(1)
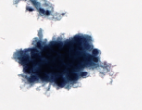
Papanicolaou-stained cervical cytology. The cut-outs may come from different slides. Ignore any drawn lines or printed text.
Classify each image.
The finding here is atypical glandular cells, favor neoplastic (AGC-FN).
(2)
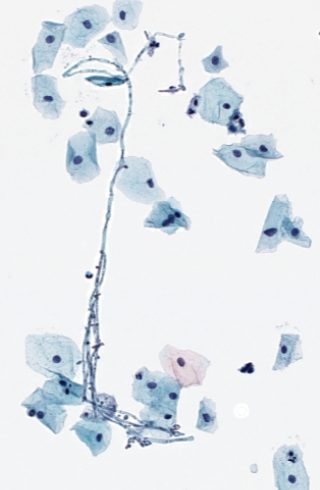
Fungal organisms morphologically consistent with Candida spp.
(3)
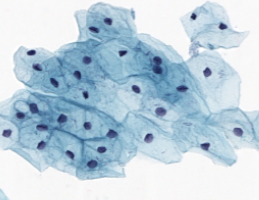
Seen here: intermediate squamous cell(s) (category: normal cellular component).
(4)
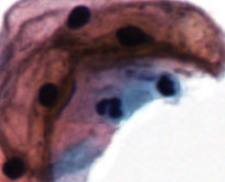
This shows superficial squamous cell(s).
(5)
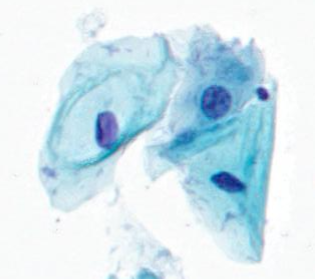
The finding here is intermediate squamous cell(s).
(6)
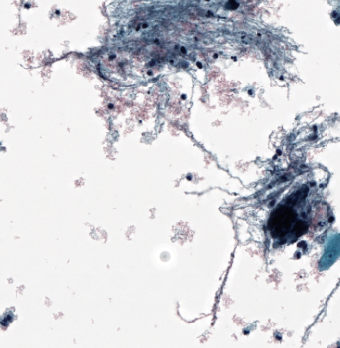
Read as fungal organisms morphologically consistent with Candida spp.
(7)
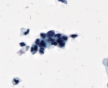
The finding here is neutrophil(s).
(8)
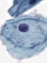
The finding here is intermediate squamous cell(s).